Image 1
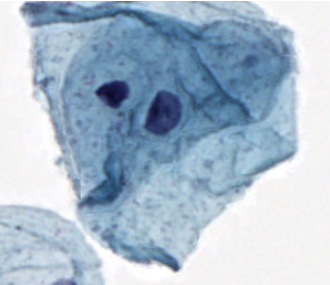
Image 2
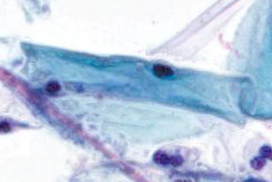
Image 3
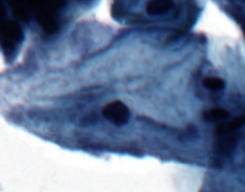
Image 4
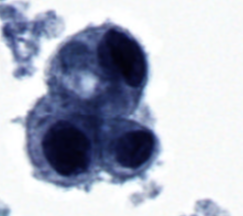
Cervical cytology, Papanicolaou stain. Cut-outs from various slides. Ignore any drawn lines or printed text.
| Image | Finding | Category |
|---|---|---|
| 1 | intermediate squamous cell(s) | normal cellular component |
| 2 | superficial squamous cell(s) | normal cellular component |
| 3 | superficial squamous cell(s) | normal cellular component |
| 4 | atypical squamous cells, cannot exclude HSIL (ASC-H) | epithelial cell abnormality, squamous |